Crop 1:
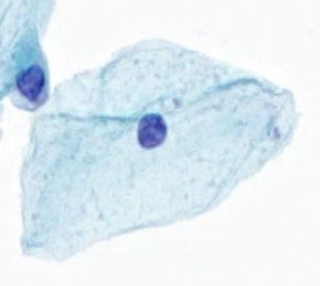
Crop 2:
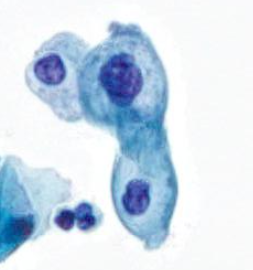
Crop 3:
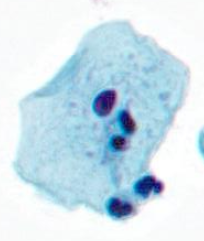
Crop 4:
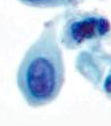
Gynecologic cytology (Pap test).
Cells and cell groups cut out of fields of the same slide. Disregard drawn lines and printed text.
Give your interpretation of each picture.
Crop 1: intermediate squamous cell(s)
Crop 2: LSIL
Crop 3: superficial squamous cell(s)
Crop 4: squamous metaplasia